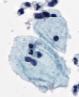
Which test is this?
Gynecologic cytology (Pap test).
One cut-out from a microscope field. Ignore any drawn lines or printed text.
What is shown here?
This shows intermediate squamous cell(s).